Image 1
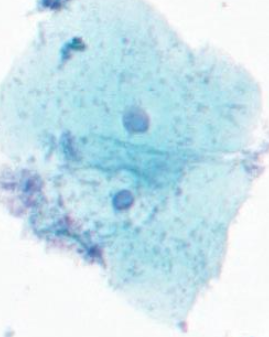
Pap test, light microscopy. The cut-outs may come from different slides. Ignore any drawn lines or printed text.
The finding here is shift in flora suggestive of bacterial vaginosis.
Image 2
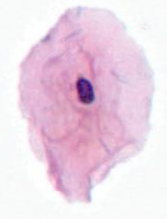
Read as superficial squamous cell(s).
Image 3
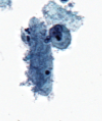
Shift in flora suggestive of bacterial vaginosis. Category: organism.
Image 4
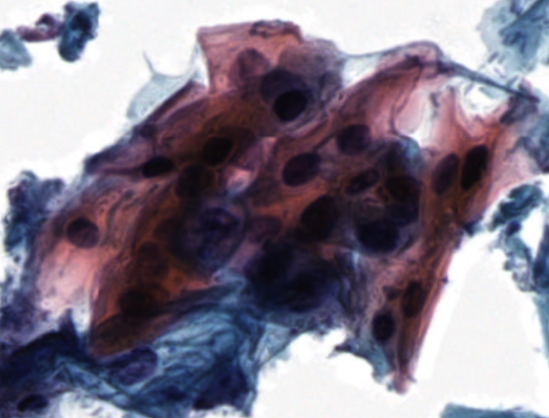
Interpretation: keratotic change.
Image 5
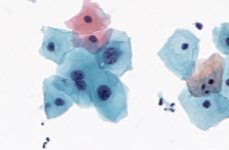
This shows low-grade squamous intraepithelial lesion (LSIL).
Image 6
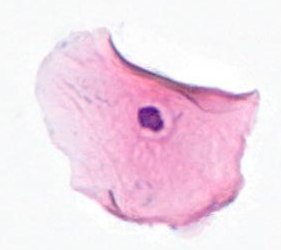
The finding here is superficial squamous cell(s).
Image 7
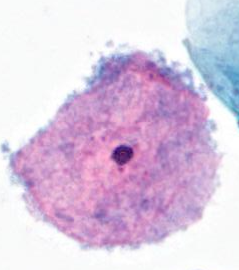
This shows shift in flora suggestive of bacterial vaginosis.
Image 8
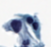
This shows ASC-H.